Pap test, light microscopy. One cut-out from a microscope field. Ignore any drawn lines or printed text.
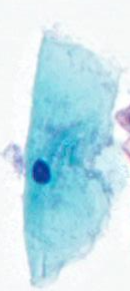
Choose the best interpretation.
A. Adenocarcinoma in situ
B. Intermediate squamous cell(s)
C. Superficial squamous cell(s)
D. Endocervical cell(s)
C. Superficial squamous cell(s)